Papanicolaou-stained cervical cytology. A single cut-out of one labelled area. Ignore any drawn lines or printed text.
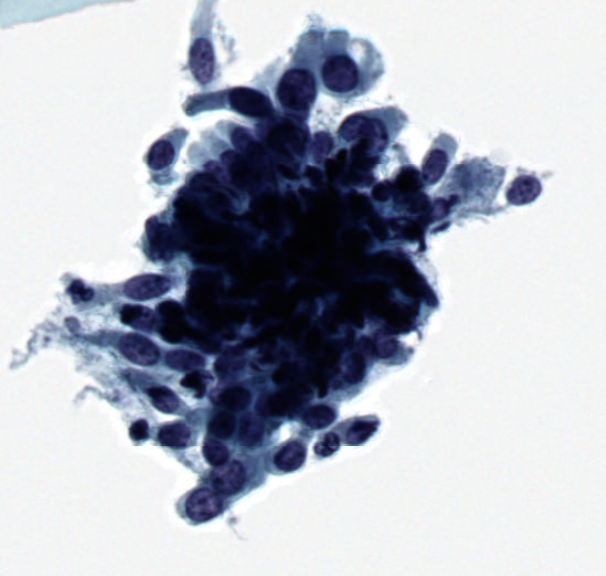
Interpretation: endocervical glandular cell(s).